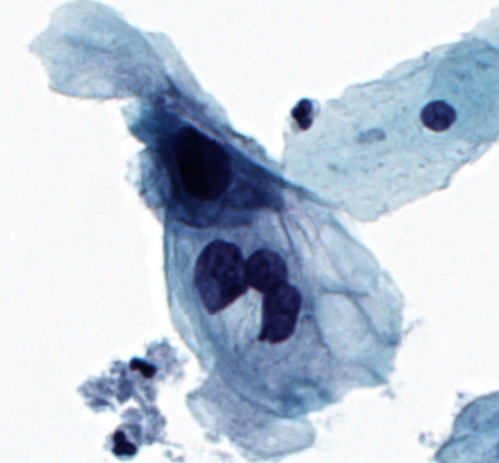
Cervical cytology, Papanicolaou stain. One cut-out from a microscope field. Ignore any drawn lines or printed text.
LSIL. Category: epithelial cell abnormality, squamous.